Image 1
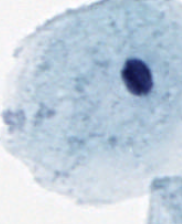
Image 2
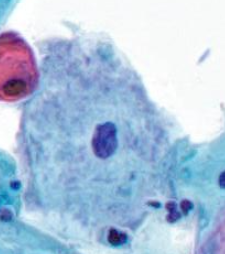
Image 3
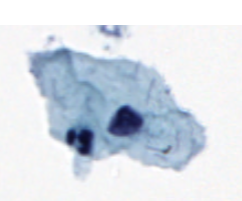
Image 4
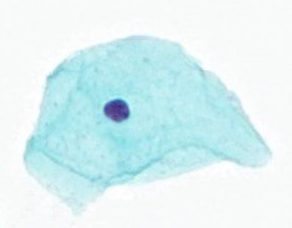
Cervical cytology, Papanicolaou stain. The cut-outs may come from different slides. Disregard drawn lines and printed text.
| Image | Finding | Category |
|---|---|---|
| 1 | superficial squamous cell(s) | normal cellular component |
| 2 | Gardnerella vaginalis (shift in flora suggestive of bacterial vaginosis) | organism |
| 3 | intermediate squamous cell(s) | normal cellular component |
| 4 | superficial squamous cell(s) | normal cellular component |